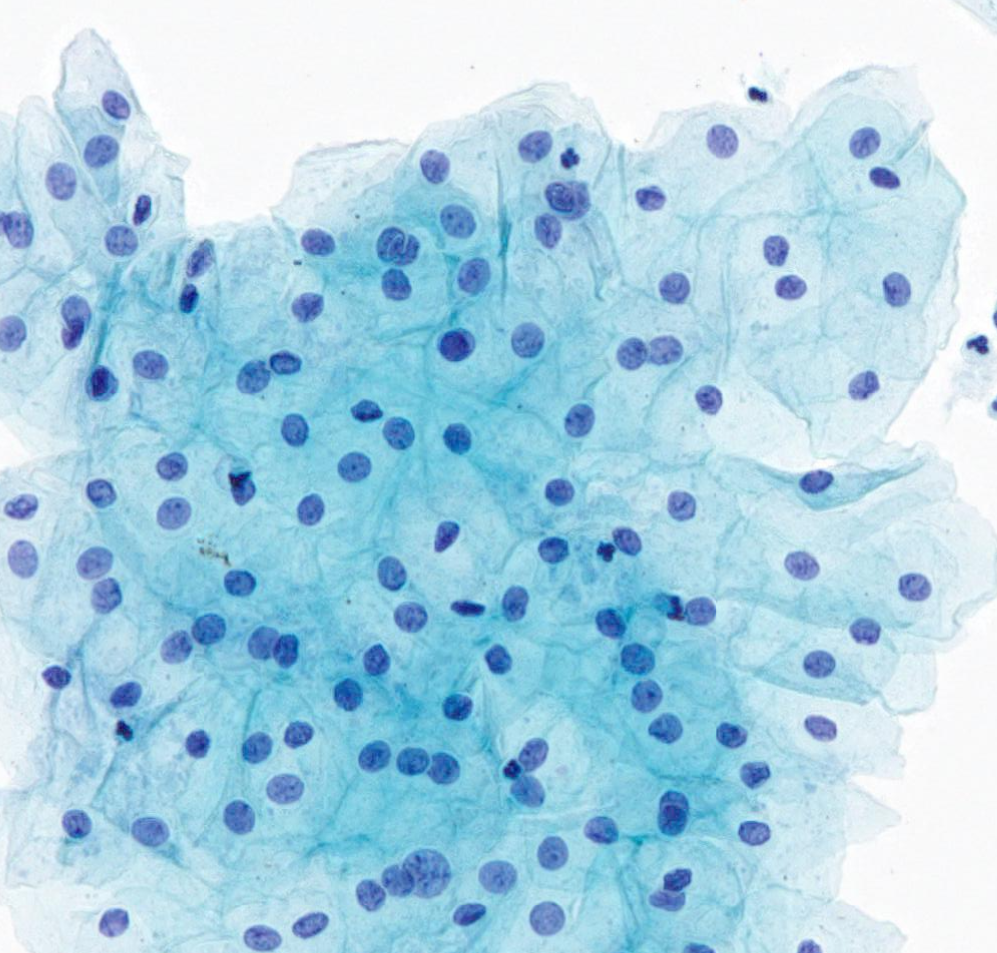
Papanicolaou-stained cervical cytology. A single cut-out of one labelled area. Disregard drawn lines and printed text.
Intermediate squamous cell(s). Category: normal cellular component.